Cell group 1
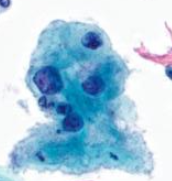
Cervical Pap test under the microscope.
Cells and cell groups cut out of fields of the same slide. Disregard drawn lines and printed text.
Finding: low-grade squamous intraepithelial lesion (LSIL)
Category: epithelial cell abnormality, squamous
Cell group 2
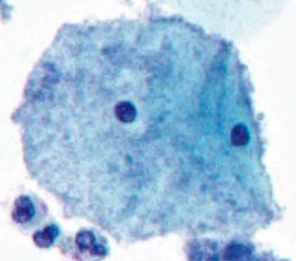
Finding: Gardnerella vaginalis (shift in flora suggestive of bacterial vaginosis)
Category: organism
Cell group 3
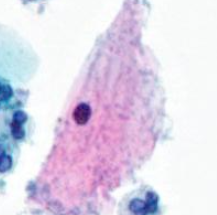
Finding: superficial squamous cell(s)
Category: normal cellular component